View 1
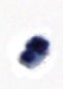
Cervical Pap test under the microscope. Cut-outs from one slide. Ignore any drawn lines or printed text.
Neutrophil(s).
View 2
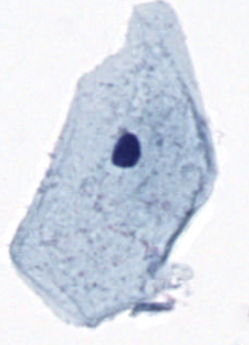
Interpretation: intermediate squamous cell(s).
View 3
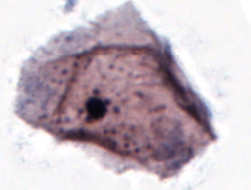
Superficial squamous cell(s). Category: normal cellular component.
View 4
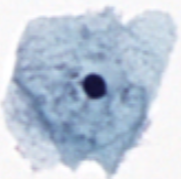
Read as superficial squamous cell(s).
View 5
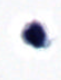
Interpretation: neutrophil(s).
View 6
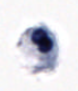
Read as neutrophil(s).
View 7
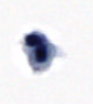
Neutrophil(s).
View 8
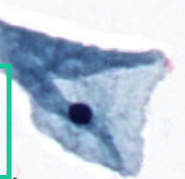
Interpretation: superficial squamous cell(s).